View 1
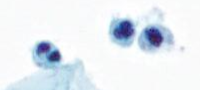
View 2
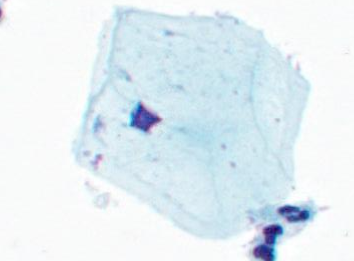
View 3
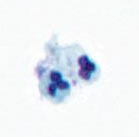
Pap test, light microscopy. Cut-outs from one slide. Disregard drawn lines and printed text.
View 1: neutrophil(s)
View 2: intermediate squamous cell(s)
View 3: neutrophil(s)